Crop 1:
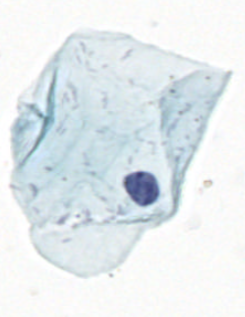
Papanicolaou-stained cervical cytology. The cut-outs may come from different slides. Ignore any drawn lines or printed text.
The finding here is intermediate squamous cell(s).
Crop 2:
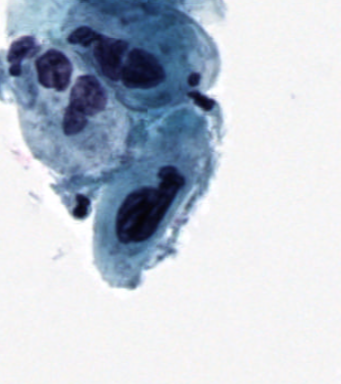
This shows ASC-H.
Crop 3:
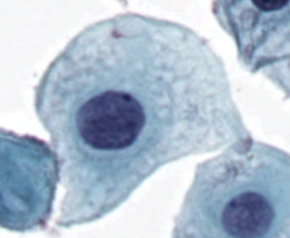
Squamous metaplasia.